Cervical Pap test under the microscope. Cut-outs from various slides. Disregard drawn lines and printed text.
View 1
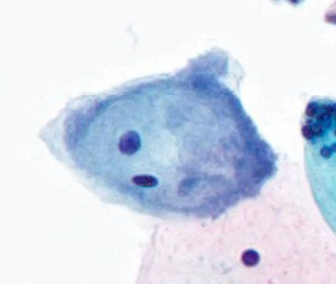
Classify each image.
This shows Gardnerella vaginalis.
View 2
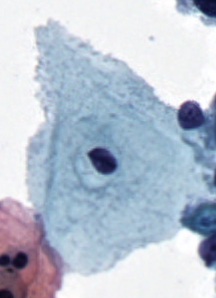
Intermediate squamous cell(s). Category: normal cellular component.
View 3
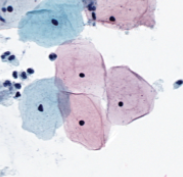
Superficial squamous cell(s).
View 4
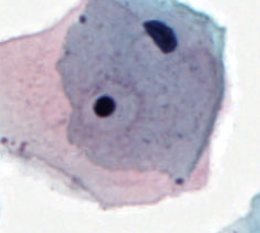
Read as superficial squamous cell(s).
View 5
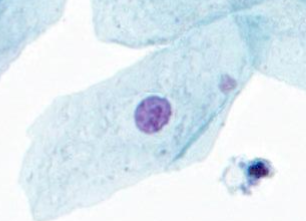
Seen here: intermediate squamous cell(s) (category: normal cellular component).